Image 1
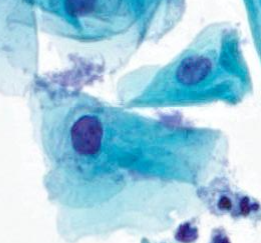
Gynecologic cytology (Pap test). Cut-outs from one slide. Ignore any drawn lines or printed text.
Read as intermediate squamous cell(s).
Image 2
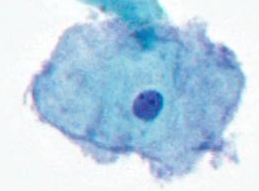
The finding here is Gardnerella vaginalis (shift in flora suggestive of bacterial vaginosis).
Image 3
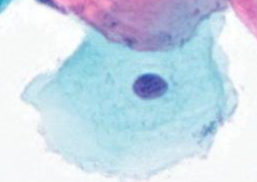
Seen here: intermediate squamous cell(s) (category: normal cellular component).
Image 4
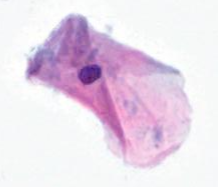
This shows superficial squamous cell(s).